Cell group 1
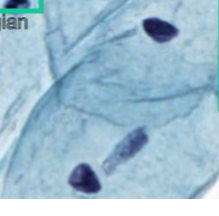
Cervical Pap test under the microscope.
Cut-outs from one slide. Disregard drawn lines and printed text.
Finding: intermediate squamous cell(s)
Category: normal cellular component
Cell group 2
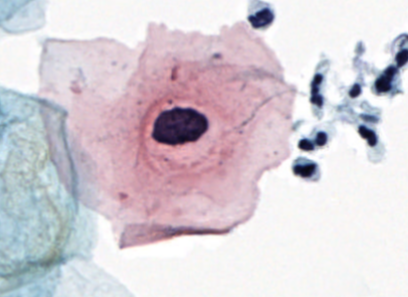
Finding: atypical squamous cells of undetermined significance (ASC-US)
Category: epithelial cell abnormality, squamous
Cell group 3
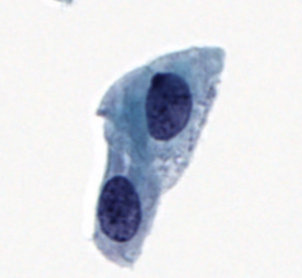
Finding: ASC-H
Category: epithelial cell abnormality, squamous